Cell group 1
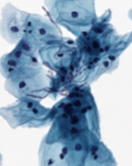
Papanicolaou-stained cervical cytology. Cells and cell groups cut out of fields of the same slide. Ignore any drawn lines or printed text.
Fungal organisms morphologically consistent with Candida spp. Category: organism.
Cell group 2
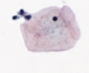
Superficial squamous cell(s). Category: normal cellular component.
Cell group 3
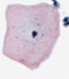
Superficial squamous cell(s). Category: normal cellular component.
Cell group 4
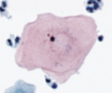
Superficial squamous cell(s). Category: normal cellular component.